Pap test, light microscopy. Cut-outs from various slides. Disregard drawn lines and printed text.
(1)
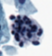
The finding here is neutrophil(s).
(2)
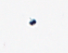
This shows neutrophil(s).
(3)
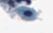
The finding here is parabasal cell(s).
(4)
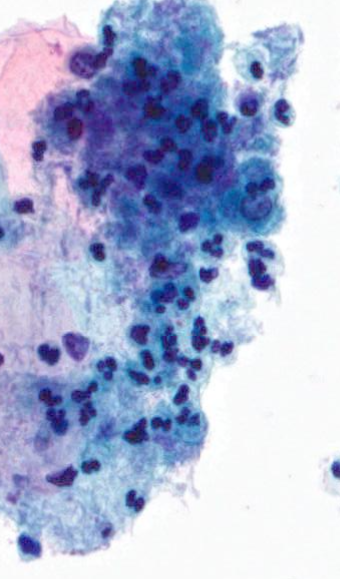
Interpretation: neutrophil(s).
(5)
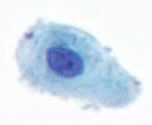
Interpretation: parabasal cell(s).